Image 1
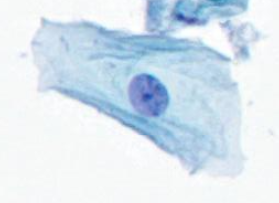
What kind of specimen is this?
Papanicolaou-stained cervical cytology.
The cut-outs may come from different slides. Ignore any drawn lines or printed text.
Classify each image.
Intermediate squamous cell(s). Category: normal cellular component.
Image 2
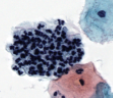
Neutrophil(s).
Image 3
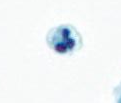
The finding here is neutrophil(s).
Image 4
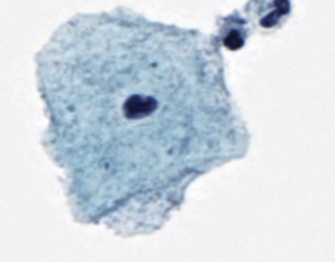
Seen here: superficial squamous cell(s) (category: normal cellular component).
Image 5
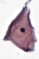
This shows superficial squamous cell(s).
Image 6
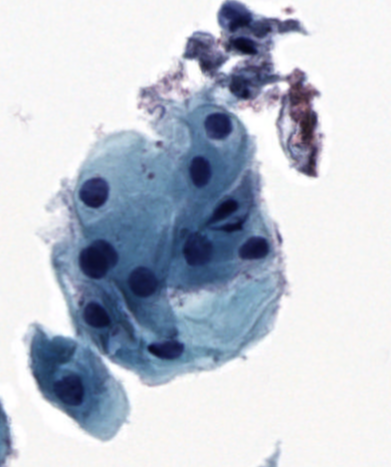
This shows squamous metaplasia.